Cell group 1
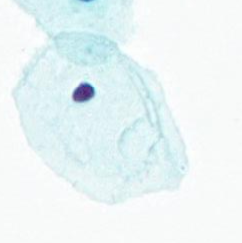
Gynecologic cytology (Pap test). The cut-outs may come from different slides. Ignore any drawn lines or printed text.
The finding here is superficial squamous cell(s).
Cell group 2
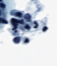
Polymorphonuclear neutrophil(s).
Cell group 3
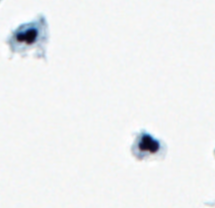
Interpretation: polymorphonuclear neutrophil(s).
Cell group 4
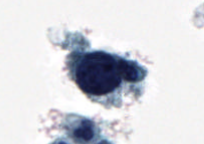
High-grade squamous intraepithelial lesion (HSIL). Category: epithelial cell abnormality, squamous.